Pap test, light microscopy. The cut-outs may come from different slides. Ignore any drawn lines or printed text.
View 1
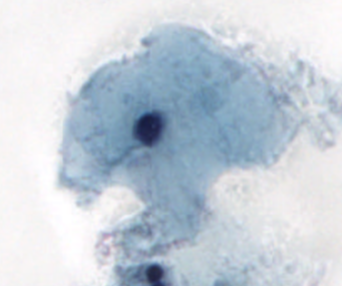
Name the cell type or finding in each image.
Superficial squamous cell(s).
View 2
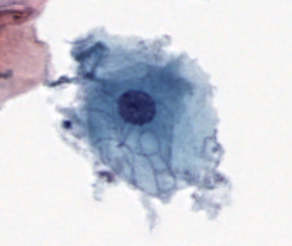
Intermediate squamous cell(s).
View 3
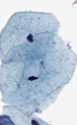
Intermediate squamous cell(s). Category: normal cellular component.
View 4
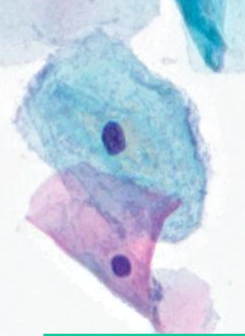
Seen here: superficial squamous cell(s) (category: normal cellular component).